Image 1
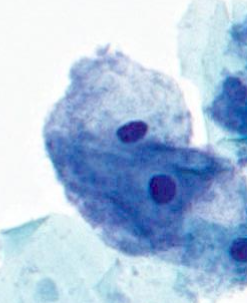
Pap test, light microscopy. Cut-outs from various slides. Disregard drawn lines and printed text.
Finding: Gardnerella vaginalis
Category: organism
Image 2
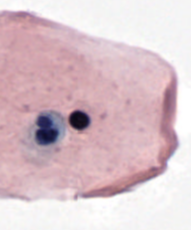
Finding: superficial squamous cell(s)
Category: normal cellular component